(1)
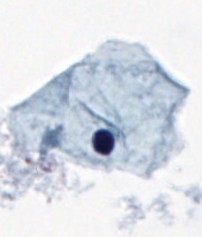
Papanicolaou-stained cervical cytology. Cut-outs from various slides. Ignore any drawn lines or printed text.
Seen here: intermediate squamous cell(s) (category: normal cellular component).
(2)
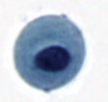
This shows squamous cell(s) with repair.
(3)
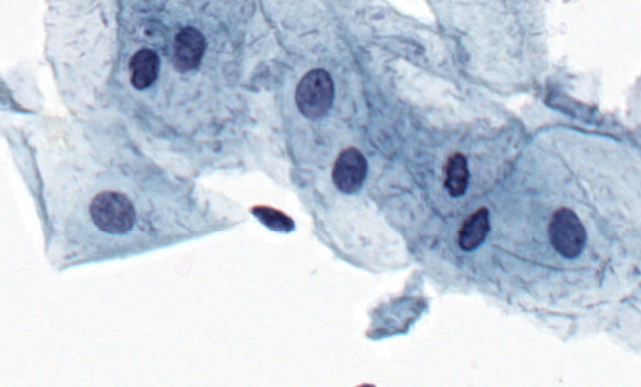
Intermediate squamous cell(s).
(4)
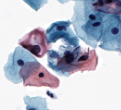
Low-grade squamous intraepithelial lesion (LSIL).